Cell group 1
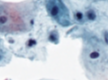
Gynecologic cytology (Pap test).
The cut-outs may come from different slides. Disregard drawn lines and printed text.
{"finding": "Trichomonas vaginalis", "category": "organism"}
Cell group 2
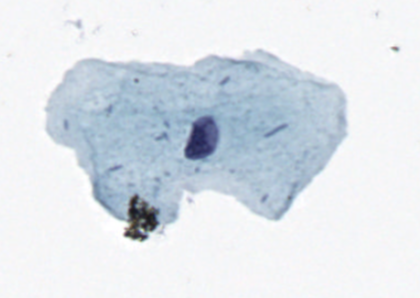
{"finding": "intermediate squamous cell(s)", "category": "normal cellular component"}
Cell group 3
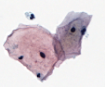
{"finding": "superficial squamous cell(s)", "category": "normal cellular component"}
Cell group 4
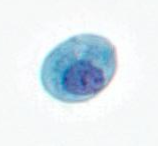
{"finding": "squamous metaplasia", "category": "non-neoplastic finding"}
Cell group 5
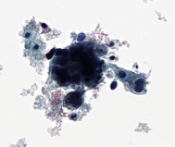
{"finding": "HSIL", "category": "epithelial cell abnormality, squamous"}